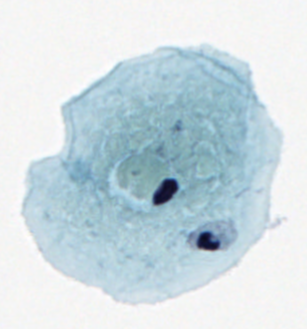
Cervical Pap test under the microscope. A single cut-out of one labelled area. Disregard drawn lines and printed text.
Read as intermediate squamous cell(s).